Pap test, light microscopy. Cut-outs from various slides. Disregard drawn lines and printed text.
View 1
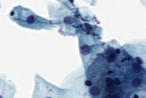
Finding: fungal organisms morphologically consistent with Candida spp.
Category: organism
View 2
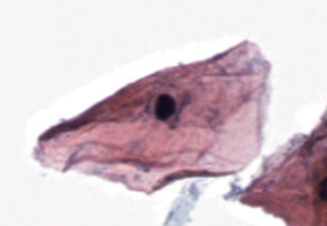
Finding: superficial squamous cell(s)
Category: normal cellular component
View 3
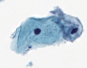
Finding: intermediate squamous cell(s)
Category: normal cellular component
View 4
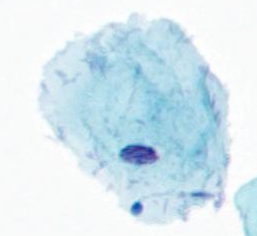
Finding: intermediate squamous cell(s)
Category: normal cellular component